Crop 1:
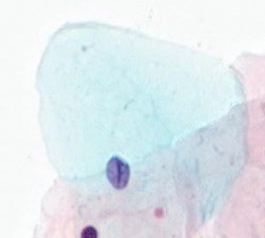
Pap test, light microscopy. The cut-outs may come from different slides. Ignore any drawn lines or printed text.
Seen here: intermediate squamous cell(s) (category: normal cellular component).
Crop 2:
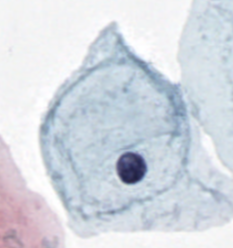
This shows intermediate squamous cell(s).
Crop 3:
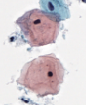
This shows superficial squamous cell(s).
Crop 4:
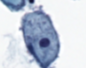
The finding here is Gardnerella vaginalis (shift in flora suggestive of bacterial vaginosis).
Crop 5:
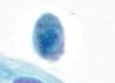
Seen here: Trichomonas vaginalis (category: organism).
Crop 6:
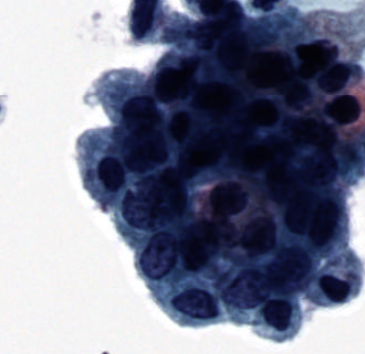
The finding here is ASC-H.
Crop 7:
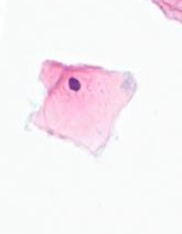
This shows superficial squamous cell(s).
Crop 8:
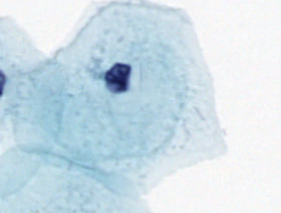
Seen here: intermediate squamous cell(s) (category: normal cellular component).